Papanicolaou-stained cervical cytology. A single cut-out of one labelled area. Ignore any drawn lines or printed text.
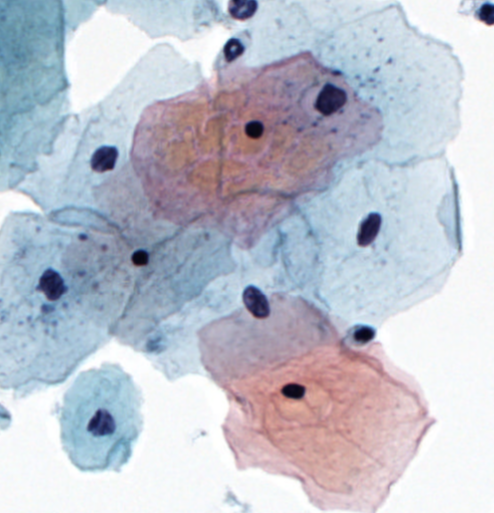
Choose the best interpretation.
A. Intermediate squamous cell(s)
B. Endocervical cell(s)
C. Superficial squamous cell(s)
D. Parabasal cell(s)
C. Superficial squamous cell(s)